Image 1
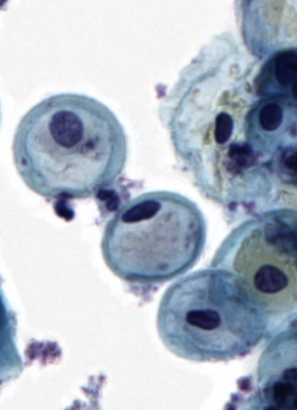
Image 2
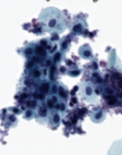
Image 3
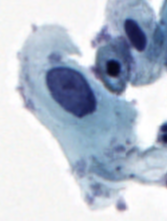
Cervical cytology, Papanicolaou stain.
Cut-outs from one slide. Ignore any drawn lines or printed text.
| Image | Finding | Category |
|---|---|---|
| 1 | parabasal cell(s) | normal cellular component |
| 2 | high-grade squamous intraepithelial lesion (HSIL) | epithelial cell abnormality, squamous |
| 3 | atypical squamous cells, cannot exclude HSIL (ASC-H) | epithelial cell abnormality, squamous |